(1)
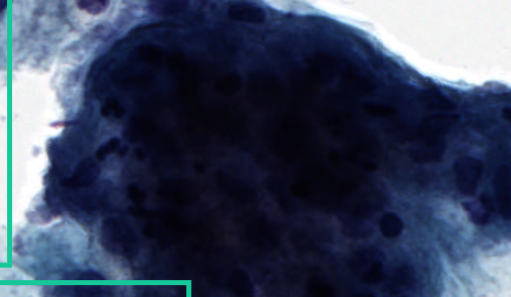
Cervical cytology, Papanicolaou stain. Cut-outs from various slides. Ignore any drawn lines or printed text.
Read as fungal organisms morphologically consistent with Candida spp.
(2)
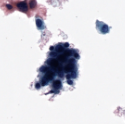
Interpretation: squamous cell carcinoma.
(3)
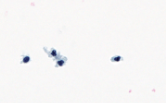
The finding here is neutrophil(s).
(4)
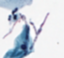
Interpretation: fungal organisms morphologically consistent with Candida spp.
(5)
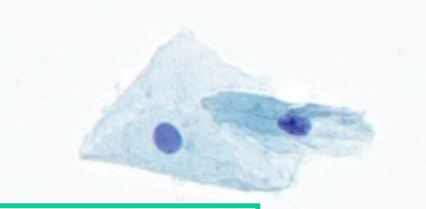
Interpretation: intermediate squamous cell(s).
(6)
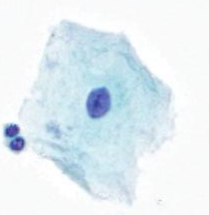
The finding here is intermediate squamous cell(s).